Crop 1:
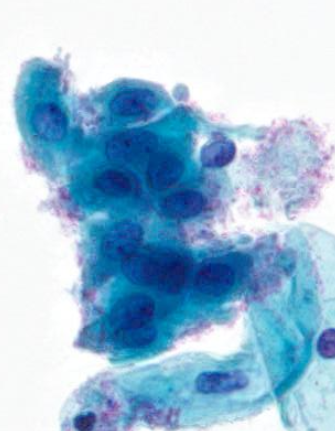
Gynecologic cytology (Pap test).
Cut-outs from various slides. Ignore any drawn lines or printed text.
Read as squamous metaplasia.
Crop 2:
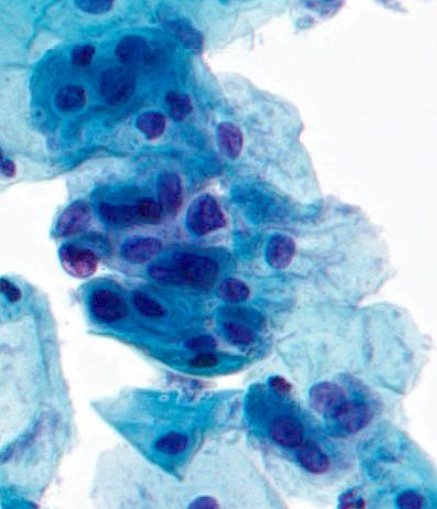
Read as atypical squamous cells, cannot exclude HSIL (ASC-H).
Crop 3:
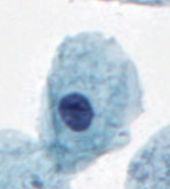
Seen here: intermediate squamous cell(s) (category: normal cellular component).
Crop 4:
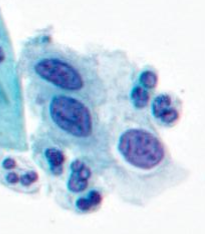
Interpretation: HSIL.